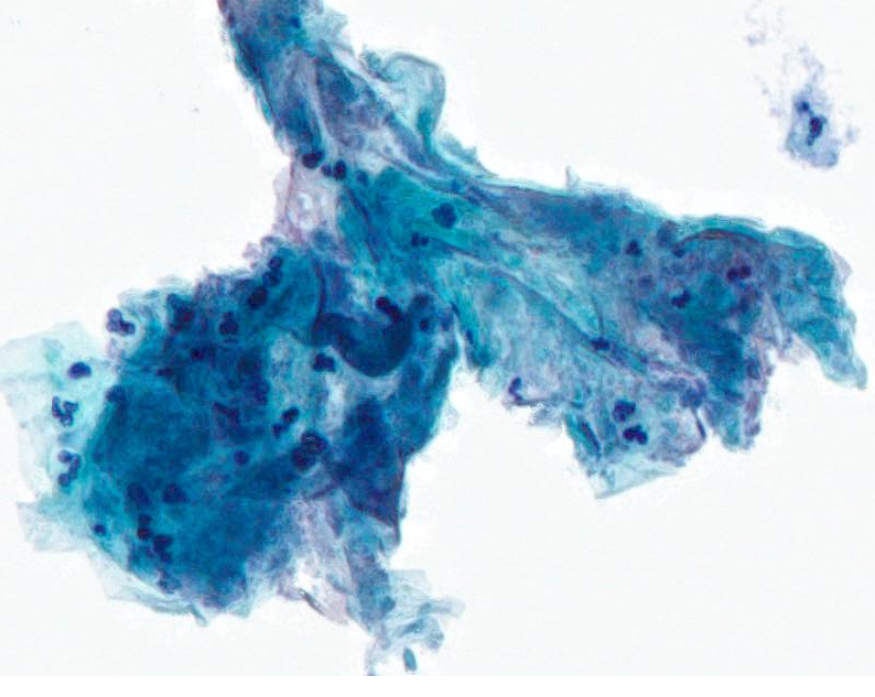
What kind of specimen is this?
Gynecologic cytology (Pap test).
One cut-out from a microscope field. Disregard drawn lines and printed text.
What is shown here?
Interpretation: superficial squamous cell(s).